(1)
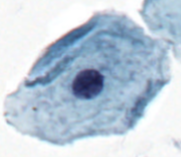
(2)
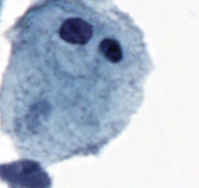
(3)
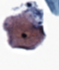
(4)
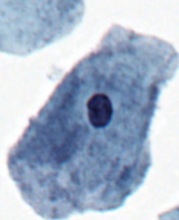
Papanicolaou-stained cervical cytology.
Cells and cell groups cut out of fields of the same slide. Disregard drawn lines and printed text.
Image 1: intermediate squamous cell(s)
Image 2: intermediate squamous cell(s)
Image 3: superficial squamous cell(s)
Image 4: intermediate squamous cell(s)